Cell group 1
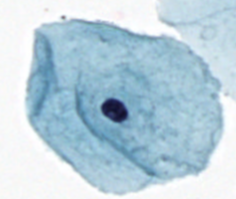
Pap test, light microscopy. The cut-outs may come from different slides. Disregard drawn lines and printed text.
{"finding": "superficial squamous cell(s)", "category": "normal cellular component"}
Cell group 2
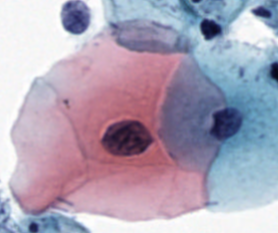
{"finding": "intermediate squamous cell(s)", "category": "normal cellular component"}
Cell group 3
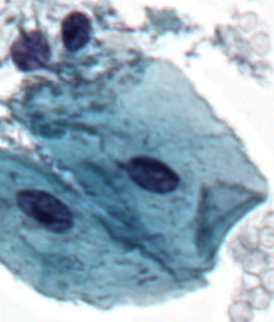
{"finding": "intermediate squamous cell(s)", "category": "normal cellular component"}
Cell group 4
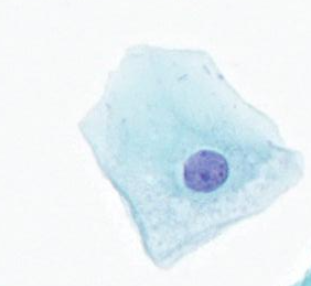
{"finding": "intermediate squamous cell(s)", "category": "normal cellular component"}
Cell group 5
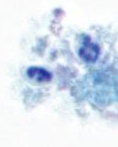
{"finding": "neutrophil(s)"}
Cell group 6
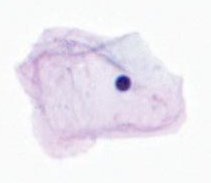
{"finding": "superficial squamous cell(s)", "category": "normal cellular component"}
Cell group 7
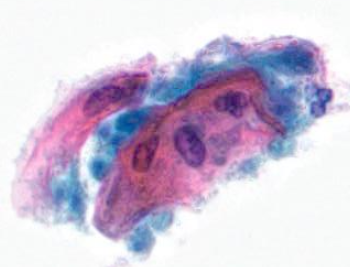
{"finding": "Trichomonas vaginalis", "category": "organism"}
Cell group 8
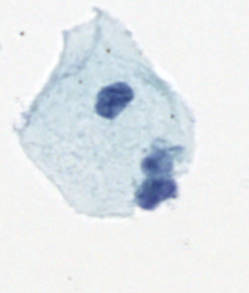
{"finding": "intermediate squamous cell(s)", "category": "normal cellular component"}